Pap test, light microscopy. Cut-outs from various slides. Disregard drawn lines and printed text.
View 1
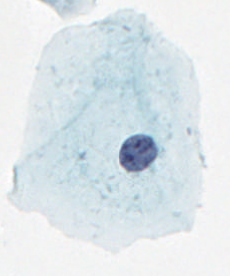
Interpretation: intermediate squamous cell(s).
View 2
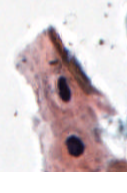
The finding here is superficial squamous cell(s).
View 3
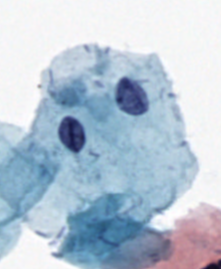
Seen here: intermediate squamous cell(s) (category: normal cellular component).
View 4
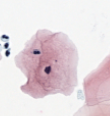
Superficial squamous cell(s).
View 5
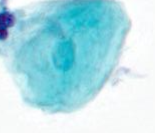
This shows intermediate squamous cell(s).